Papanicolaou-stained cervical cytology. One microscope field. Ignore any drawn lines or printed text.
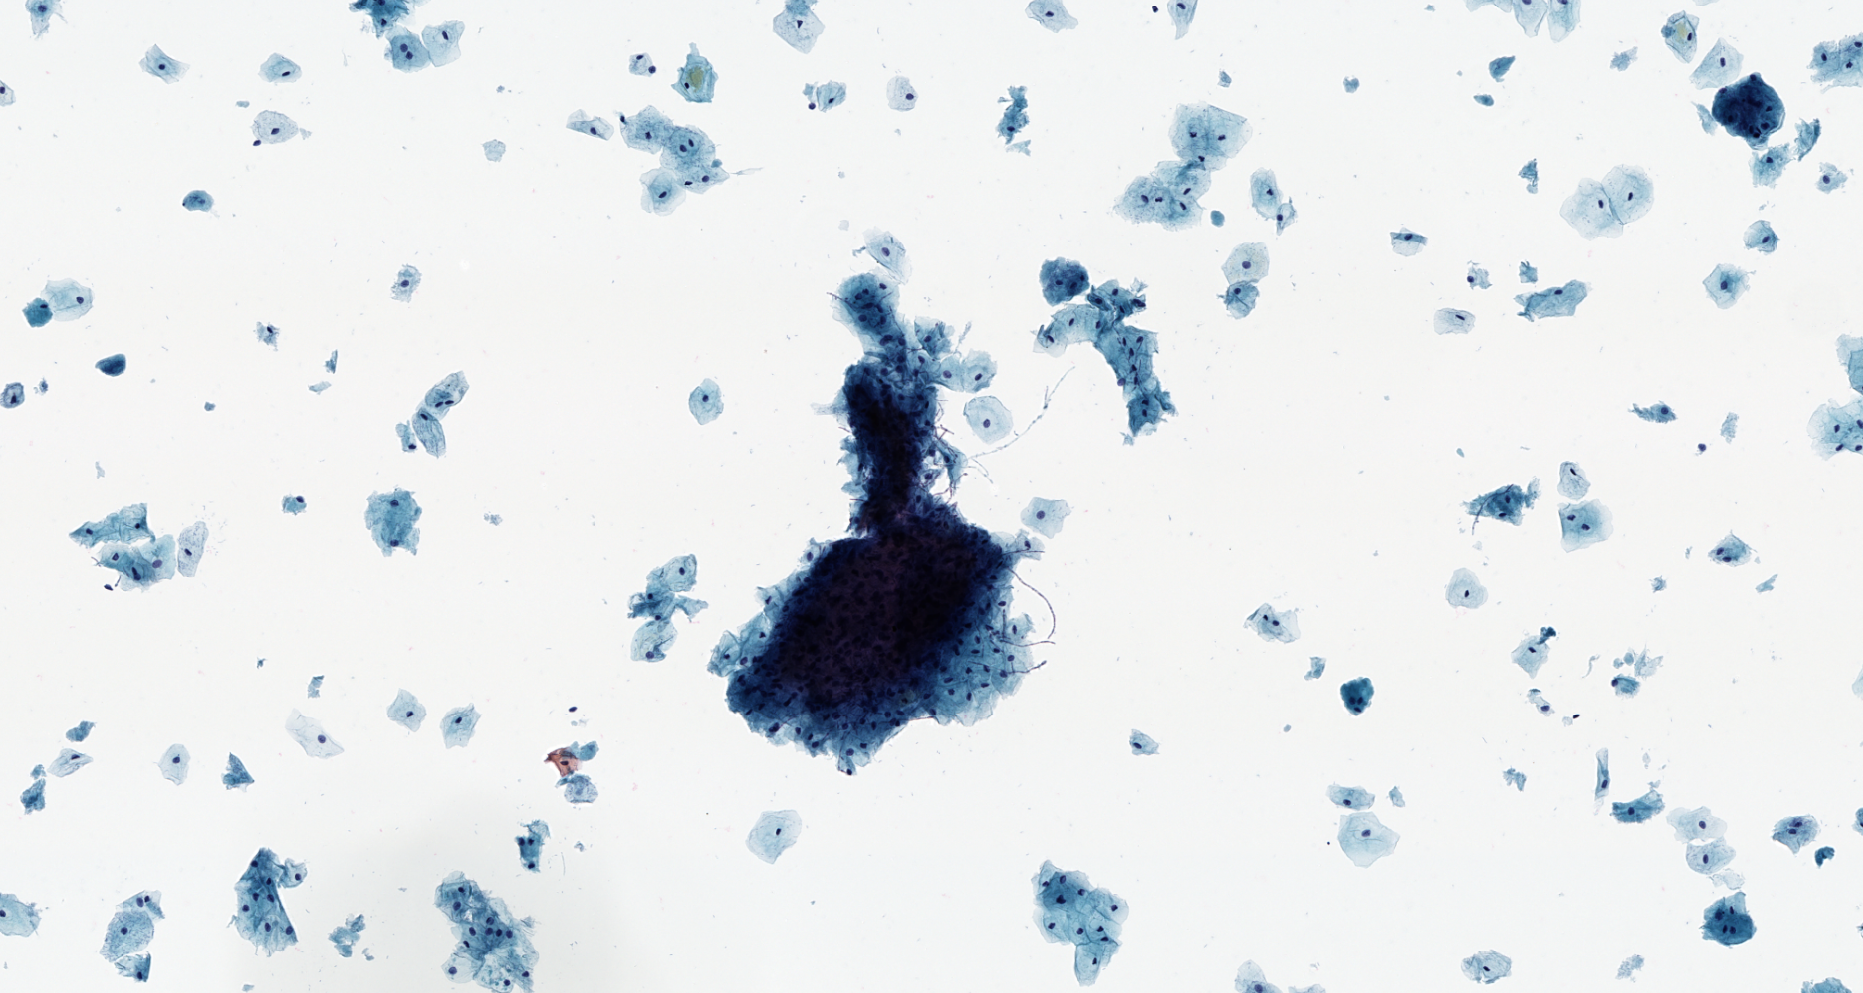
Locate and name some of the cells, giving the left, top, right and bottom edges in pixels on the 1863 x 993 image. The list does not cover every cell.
- left=552, top=95, right=764, bottom=228: superficial squamous cell(s)
- left=756, top=259, right=1081, bottom=729: Candida spp.
- left=1100, top=286, right=1178, bottom=429: Candida spp.
- left=1444, top=458, right=1536, bottom=550: Candida spp.